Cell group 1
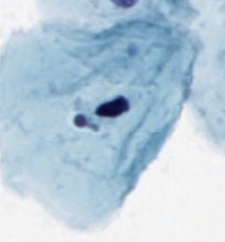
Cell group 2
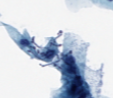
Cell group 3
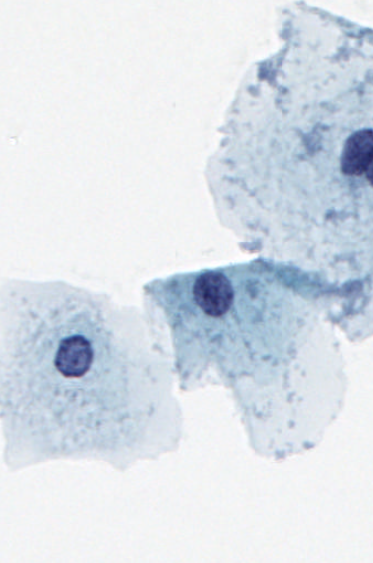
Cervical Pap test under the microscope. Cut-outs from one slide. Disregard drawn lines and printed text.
Cell group 1: superficial squamous cell(s)
Cell group 2: fungal organisms morphologically consistent with Candida spp.
Cell group 3: intermediate squamous cell(s)